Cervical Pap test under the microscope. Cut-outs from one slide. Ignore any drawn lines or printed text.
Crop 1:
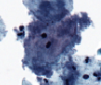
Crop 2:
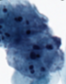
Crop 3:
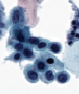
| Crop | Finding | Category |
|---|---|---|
| 1 | Gardnerella vaginalis (shift in flora suggestive of bacterial vaginosis) | organism |
| 2 | Gardnerella vaginalis (shift in flora suggestive of bacterial vaginosis) | organism |
| 3 | HSIL | epithelial cell abnormality, squamous |